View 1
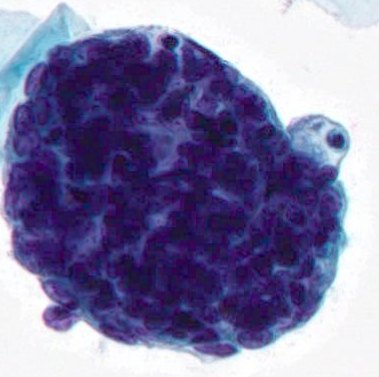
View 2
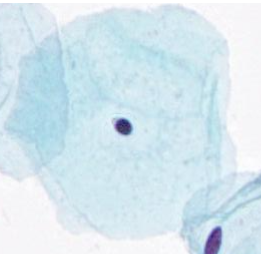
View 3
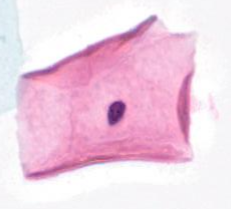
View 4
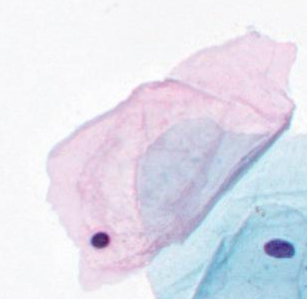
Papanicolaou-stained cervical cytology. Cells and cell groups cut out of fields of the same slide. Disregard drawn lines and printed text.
{"view_1": "endometrial cells", "view_2": "superficial squamous cell(s)", "view_3": "superficial squamous cell(s)", "view_4": "superficial squamous cell(s)"}